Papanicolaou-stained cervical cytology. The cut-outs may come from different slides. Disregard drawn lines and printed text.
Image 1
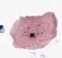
{"finding": "superficial squamous cell(s)", "category": "normal cellular component"}
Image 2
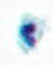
{"finding": "neutrophil(s)"}
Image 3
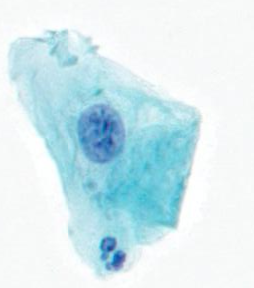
{"finding": "ASC-US", "category": "epithelial cell abnormality, squamous"}